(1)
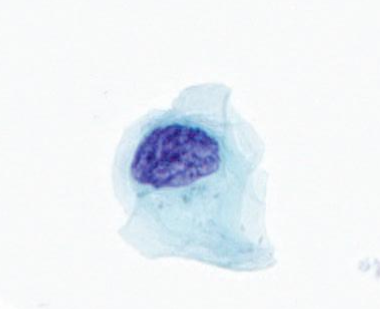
Gynecologic cytology (Pap test).
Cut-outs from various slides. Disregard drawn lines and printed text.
Finding: LSIL
Category: epithelial cell abnormality, squamous
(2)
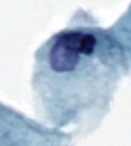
Finding: intermediate squamous cell(s)
Category: normal cellular component
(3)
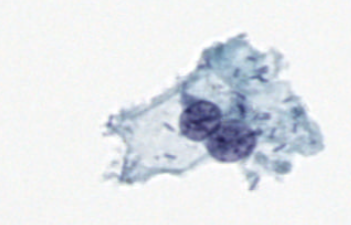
Finding: intermediate squamous cell(s)
Category: normal cellular component
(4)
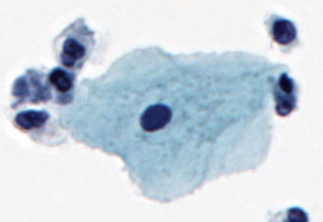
Finding: intermediate squamous cell(s)
Category: normal cellular component